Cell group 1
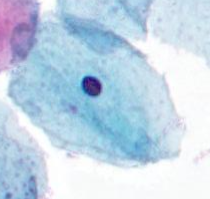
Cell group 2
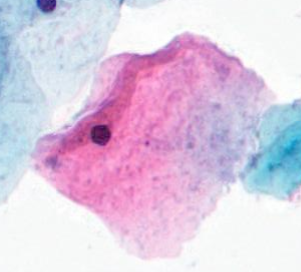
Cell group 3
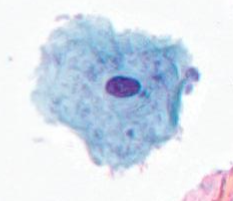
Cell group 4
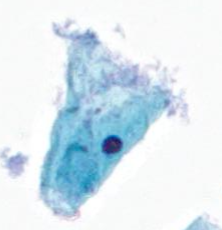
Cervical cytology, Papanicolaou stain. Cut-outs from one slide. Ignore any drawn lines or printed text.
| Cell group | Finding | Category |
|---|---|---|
| 1 | superficial squamous cell(s) | normal cellular component |
| 2 | superficial squamous cell(s) | normal cellular component |
| 3 | intermediate squamous cell(s) | normal cellular component |
| 4 | shift in flora suggestive of bacterial vaginosis | organism |